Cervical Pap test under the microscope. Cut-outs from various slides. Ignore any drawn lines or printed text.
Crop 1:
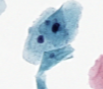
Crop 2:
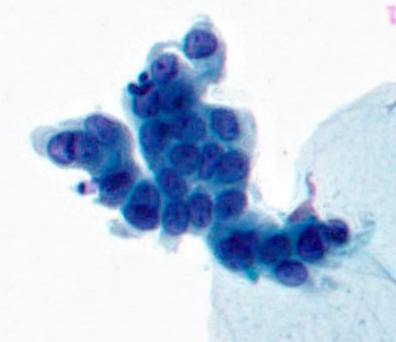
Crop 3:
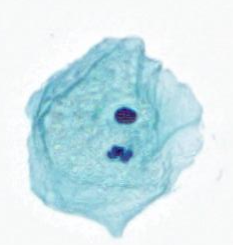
Crop 1: intermediate squamous cell(s)
Crop 2: endocervical cell(s)
Crop 3: superficial squamous cell(s)